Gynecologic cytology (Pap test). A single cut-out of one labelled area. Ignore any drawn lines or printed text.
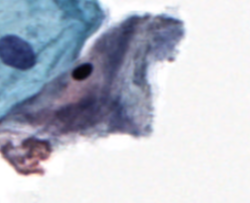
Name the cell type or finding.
Seen here: superficial squamous cell(s) (category: normal cellular component).